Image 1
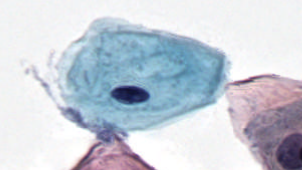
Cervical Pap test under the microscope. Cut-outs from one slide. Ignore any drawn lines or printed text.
Read as intermediate squamous cell(s).
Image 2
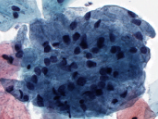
The finding here is endocervical glandular cell(s).
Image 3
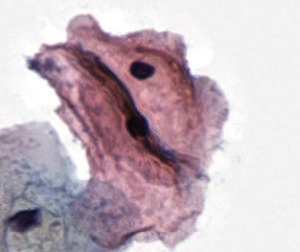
Interpretation: superficial squamous cell(s).
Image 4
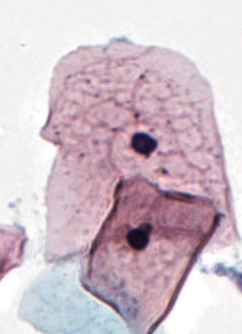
Superficial squamous cell(s).
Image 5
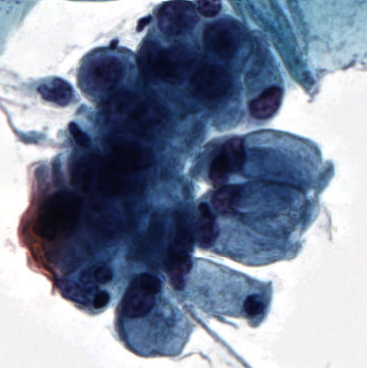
Endocervical glandular cell(s).
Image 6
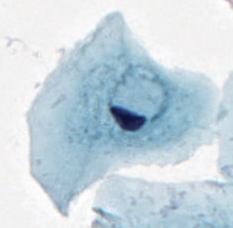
The finding here is intermediate squamous cell(s).